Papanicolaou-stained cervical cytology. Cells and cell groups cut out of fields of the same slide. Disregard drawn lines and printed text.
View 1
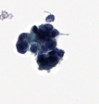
{"finding": "HSIL", "category": "epithelial cell abnormality, squamous"}
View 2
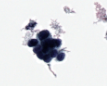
{"finding": "HSIL", "category": "epithelial cell abnormality, squamous"}
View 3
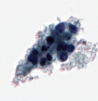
{"finding": "HSIL", "category": "epithelial cell abnormality, squamous"}
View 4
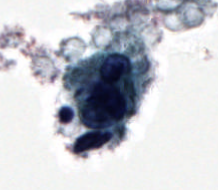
{"finding": "HSIL", "category": "epithelial cell abnormality, squamous"}
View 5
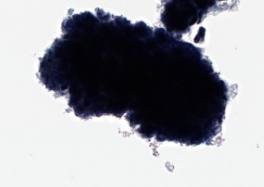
{"finding": "HSIL", "category": "epithelial cell abnormality, squamous"}
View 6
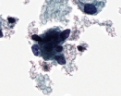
{"finding": "HSIL", "category": "epithelial cell abnormality, squamous"}